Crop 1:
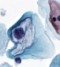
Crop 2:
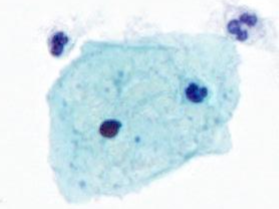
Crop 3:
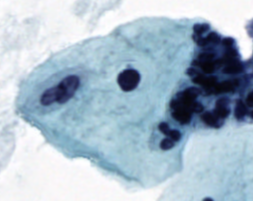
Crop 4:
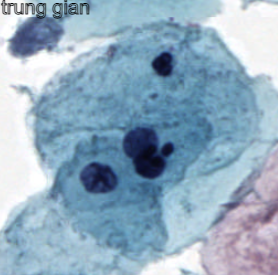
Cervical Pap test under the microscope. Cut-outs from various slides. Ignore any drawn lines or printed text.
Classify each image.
Crop 1: low-grade squamous intraepithelial lesion (LSIL)
Crop 2: superficial squamous cell(s)
Crop 3: intermediate squamous cell(s)
Crop 4: intermediate squamous cell(s)